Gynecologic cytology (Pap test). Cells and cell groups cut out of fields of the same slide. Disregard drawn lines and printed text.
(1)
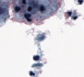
{"finding": "Trichomonas vaginalis", "category": "organism"}
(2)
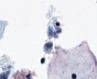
{"finding": "Trichomonas vaginalis", "category": "organism"}
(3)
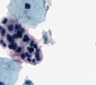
{"finding": "Trichomonas vaginalis", "category": "organism"}